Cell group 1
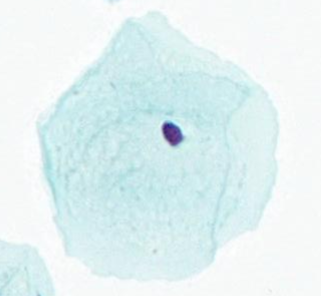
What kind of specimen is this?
Gynecologic cytology (Pap test).
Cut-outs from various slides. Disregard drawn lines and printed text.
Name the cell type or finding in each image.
Read as superficial squamous cell(s).
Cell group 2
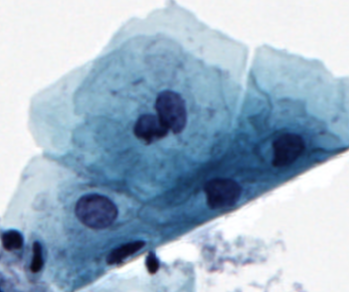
The finding here is intermediate squamous cell(s).
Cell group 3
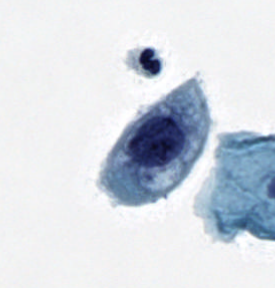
This shows squamous metaplasia.
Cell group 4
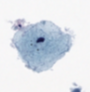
Read as superficial squamous cell(s).
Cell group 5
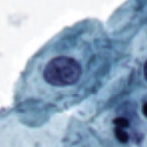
Interpretation: intermediate squamous cell(s).